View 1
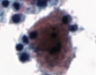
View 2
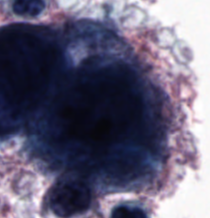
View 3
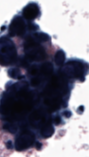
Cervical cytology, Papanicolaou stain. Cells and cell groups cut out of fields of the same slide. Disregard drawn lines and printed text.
View 1: Gardnerella vaginalis
View 2: cellular changes consistent with herpes simplex virus
View 3: cellular changes consistent with herpes simplex virus